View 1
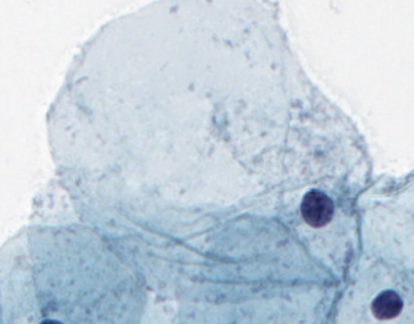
Pap test, light microscopy.
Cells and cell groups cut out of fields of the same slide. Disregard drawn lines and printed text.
Interpretation: intermediate squamous cell(s).
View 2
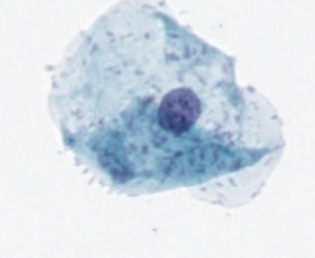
Seen here: intermediate squamous cell(s) (category: normal cellular component).
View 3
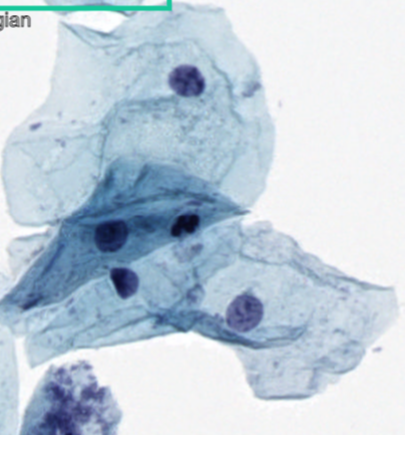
Intermediate squamous cell(s).
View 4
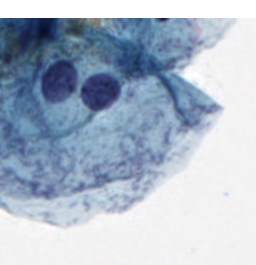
Intermediate squamous cell(s).
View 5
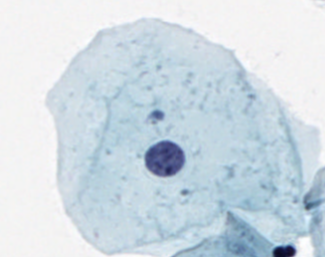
This shows intermediate squamous cell(s).
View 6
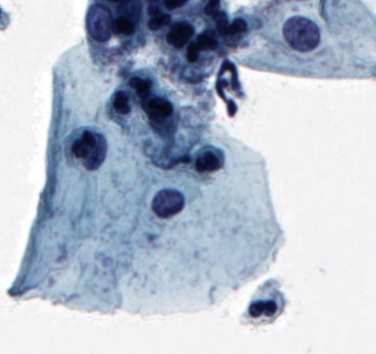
This shows intermediate squamous cell(s).
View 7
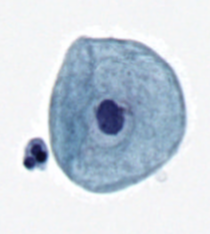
Squamous metaplasia.
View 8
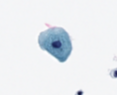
Interpretation: squamous metaplasia.